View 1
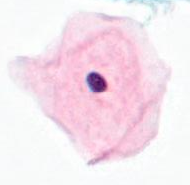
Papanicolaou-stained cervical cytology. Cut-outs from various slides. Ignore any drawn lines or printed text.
Finding: superficial squamous cell(s)
Category: normal cellular component
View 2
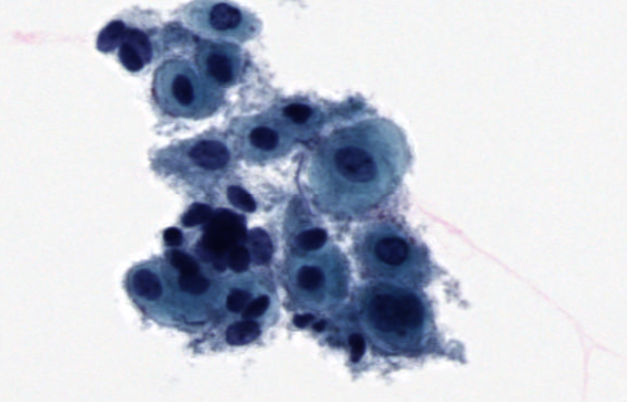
Finding: squamous metaplasia
Category: non-neoplastic finding
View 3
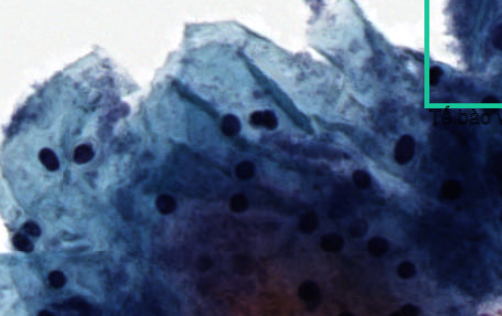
Finding: intermediate squamous cell(s)
Category: normal cellular component
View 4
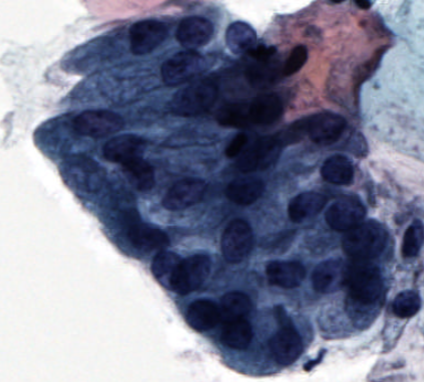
Finding: endocervical glandular cell(s)
Category: normal cellular component
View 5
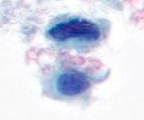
Finding: high-grade squamous intraepithelial lesion (HSIL)
Category: epithelial cell abnormality, squamous